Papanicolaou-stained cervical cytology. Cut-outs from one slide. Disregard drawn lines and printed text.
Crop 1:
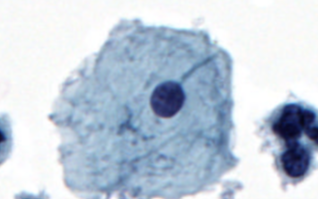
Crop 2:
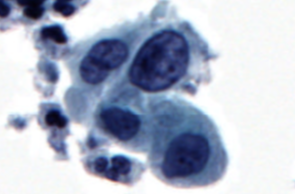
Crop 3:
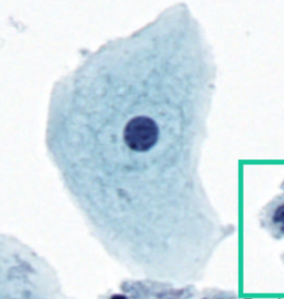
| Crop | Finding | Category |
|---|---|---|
| 1 | intermediate squamous cell(s) | normal cellular component |
| 2 | ASC-H | epithelial cell abnormality, squamous |
| 3 | intermediate squamous cell(s) | normal cellular component |